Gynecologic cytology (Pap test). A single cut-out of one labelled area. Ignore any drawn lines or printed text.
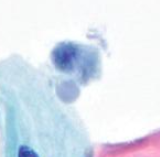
Interpretation: Trichomonas vaginalis.